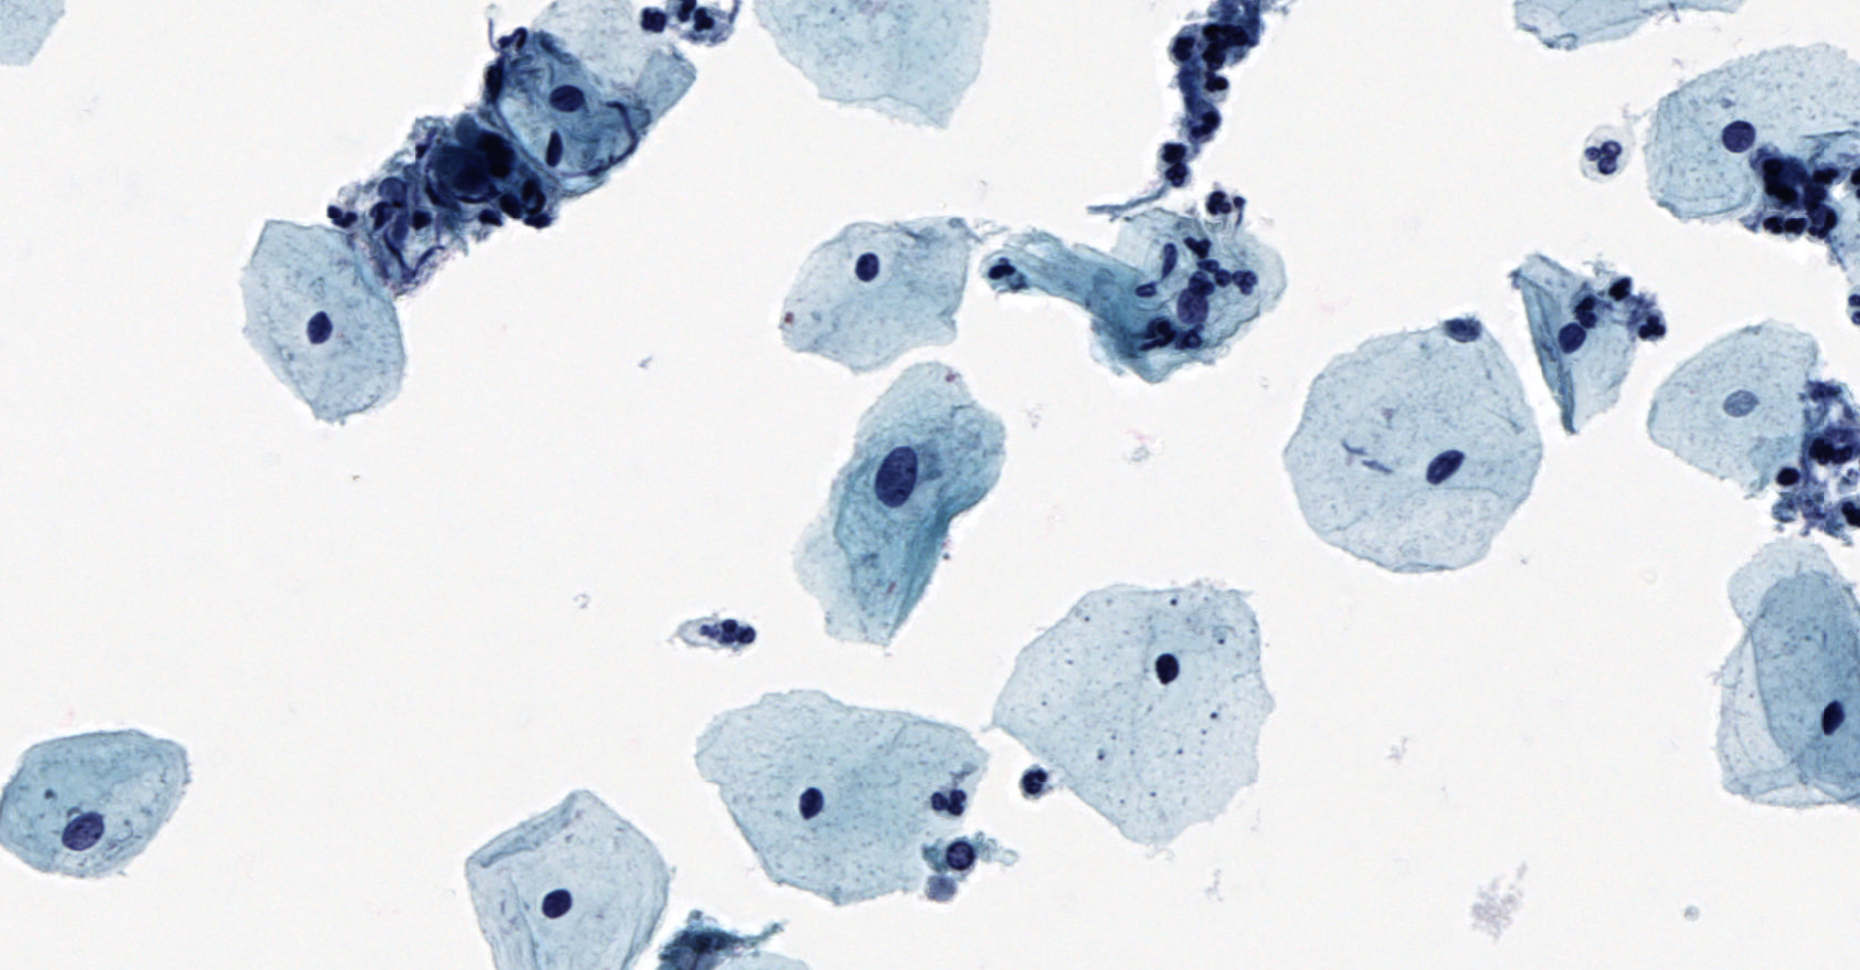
Papanicolaou-stained cervical cytology.
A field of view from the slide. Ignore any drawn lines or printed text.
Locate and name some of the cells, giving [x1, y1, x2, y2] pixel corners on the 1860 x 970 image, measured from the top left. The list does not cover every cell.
1. Intermediate squamous cell(s): [0, 709, 262, 943]
2. Superficial squamous cell(s): [207, 143, 500, 438]
3. Superficial squamous cell(s): [454, 788, 688, 970]
4. Superficial squamous cell(s): [728, 158, 1042, 351]
5. Intermediate squamous cell(s): [784, 364, 1003, 659]
6. Superficial squamous cell(s): [986, 587, 1381, 866]
7. Neutrophil(s): [1117, 18, 1342, 226]
8. Intermediate squamous cell(s): [1250, 265, 1593, 574]
9. Intermediate squamous cell(s): [1626, 38, 1860, 265]
10. Superficial squamous cell(s): [1689, 534, 1860, 834]